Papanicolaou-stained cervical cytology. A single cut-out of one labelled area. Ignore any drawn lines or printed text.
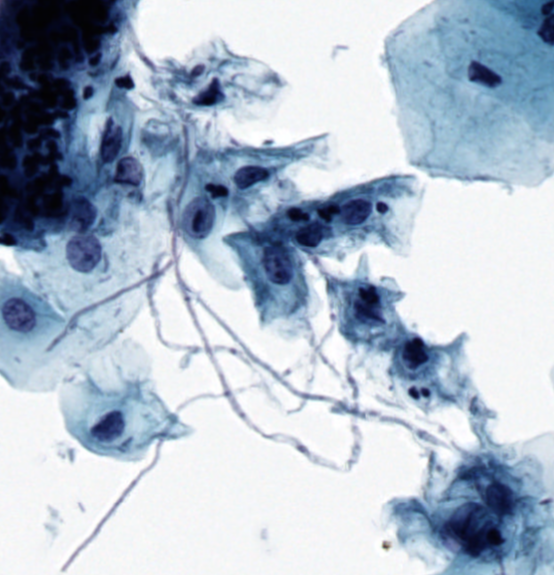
Finding: fungal organisms morphologically consistent with Candida spp.
Category: organism